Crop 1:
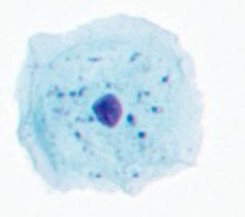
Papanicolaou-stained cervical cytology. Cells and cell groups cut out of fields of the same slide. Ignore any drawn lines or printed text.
Seen here: intermediate squamous cell(s) (category: normal cellular component).
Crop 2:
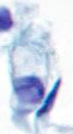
Endocervical glandular cell(s).
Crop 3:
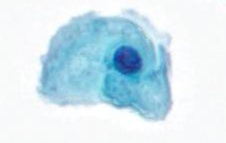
Seen here: intermediate squamous cell(s) (category: normal cellular component).
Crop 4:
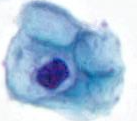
Atypical squamous cells of undetermined significance (ASC-US). Category: epithelial cell abnormality, squamous.
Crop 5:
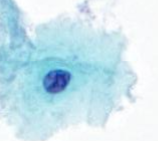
Intermediate squamous cell(s). Category: normal cellular component.
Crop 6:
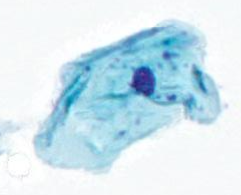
Seen here: superficial squamous cell(s) (category: normal cellular component).
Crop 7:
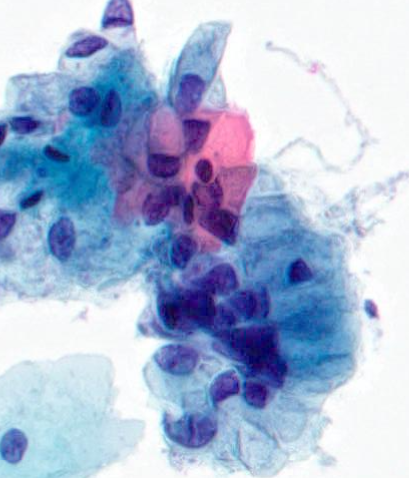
Endocervical glandular cell(s). Category: normal cellular component.
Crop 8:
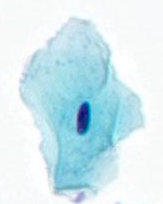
Superficial squamous cell(s).